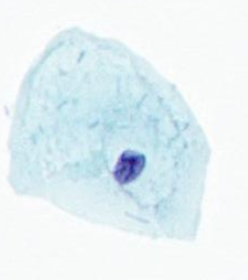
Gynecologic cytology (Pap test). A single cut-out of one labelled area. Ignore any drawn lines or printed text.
The finding here is superficial squamous cell(s).